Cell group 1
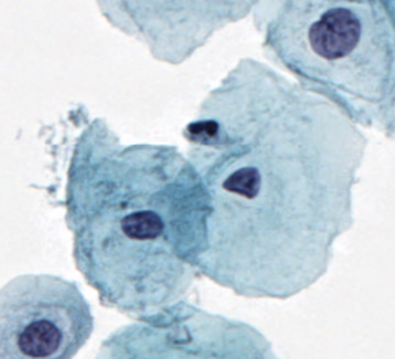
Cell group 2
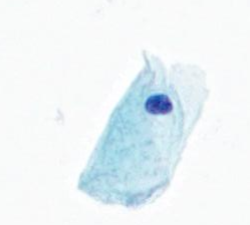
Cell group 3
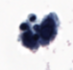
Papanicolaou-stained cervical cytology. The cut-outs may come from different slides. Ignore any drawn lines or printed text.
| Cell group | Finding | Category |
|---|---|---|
| 1 | intermediate squamous cell(s) | normal cellular component |
| 2 | intermediate squamous cell(s) | normal cellular component |
| 3 | cell(s) infected with herpes simplex virus (HSV) | organism |